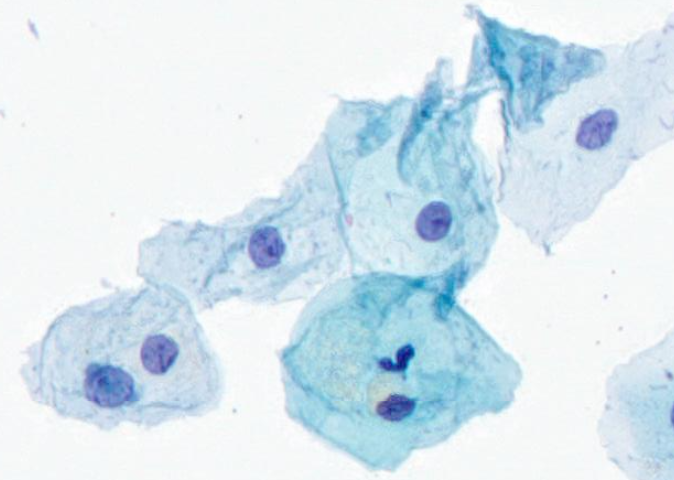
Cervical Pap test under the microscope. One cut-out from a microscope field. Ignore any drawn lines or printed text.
Seen here: intermediate squamous cell(s) (category: normal cellular component).